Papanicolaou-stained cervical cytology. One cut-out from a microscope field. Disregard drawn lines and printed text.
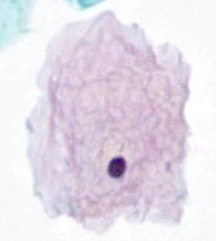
Seen here: superficial squamous cell(s) (category: normal cellular component).